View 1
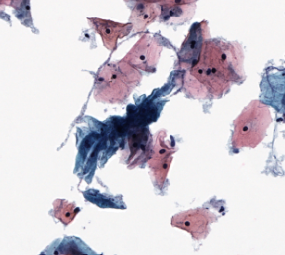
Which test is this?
Cervical cytology, Papanicolaou stain.
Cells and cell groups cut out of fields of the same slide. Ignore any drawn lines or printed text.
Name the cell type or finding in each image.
Read as Candida spp.
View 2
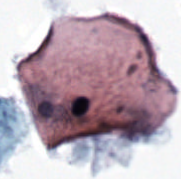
Superficial squamous cell(s).
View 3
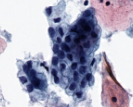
Interpretation: endocervical cell(s).